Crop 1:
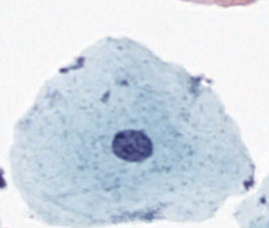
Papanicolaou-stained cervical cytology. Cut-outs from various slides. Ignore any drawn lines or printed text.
This shows intermediate squamous cell(s).
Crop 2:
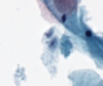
Read as Trichomonas vaginalis.
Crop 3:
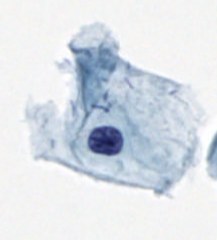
Intermediate squamous cell(s).